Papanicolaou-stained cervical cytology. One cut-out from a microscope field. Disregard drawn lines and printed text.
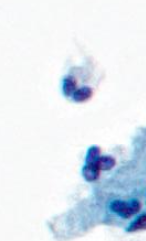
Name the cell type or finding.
This shows polymorphonuclear neutrophil(s).